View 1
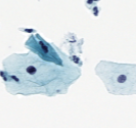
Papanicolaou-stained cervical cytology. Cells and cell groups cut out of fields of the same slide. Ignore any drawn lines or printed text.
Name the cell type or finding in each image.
Intermediate squamous cell(s).
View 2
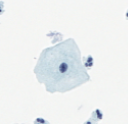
Interpretation: intermediate squamous cell(s).
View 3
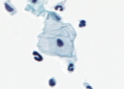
This shows intermediate squamous cell(s).
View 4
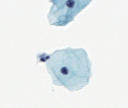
Interpretation: intermediate squamous cell(s).